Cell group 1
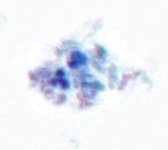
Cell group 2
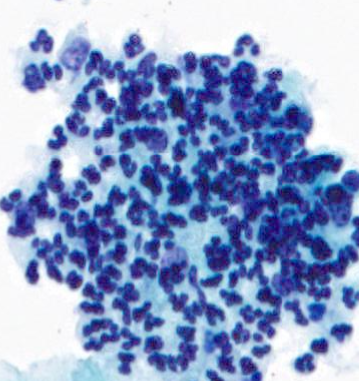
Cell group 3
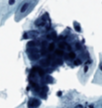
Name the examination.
Cervical Pap test under the microscope.
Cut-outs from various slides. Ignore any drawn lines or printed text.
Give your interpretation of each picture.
Cell group 1: neutrophil(s)
Cell group 2: neutrophil(s)
Cell group 3: endocervical glandular cell(s)